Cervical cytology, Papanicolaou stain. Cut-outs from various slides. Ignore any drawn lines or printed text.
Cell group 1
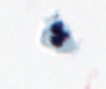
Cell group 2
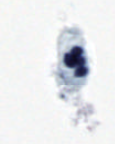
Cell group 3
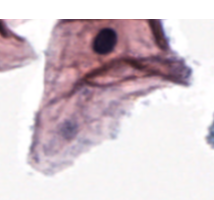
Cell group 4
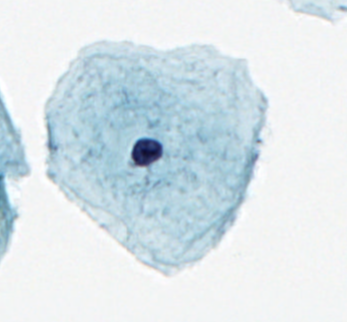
Cell group 1: neutrophil(s)
Cell group 2: neutrophil(s)
Cell group 3: superficial squamous cell(s)
Cell group 4: intermediate squamous cell(s)